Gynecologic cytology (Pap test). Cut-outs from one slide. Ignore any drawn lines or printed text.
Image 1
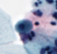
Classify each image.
Read as squamous metaplasia.
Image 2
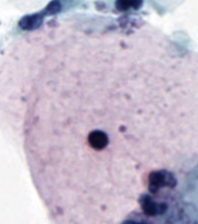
Read as superficial squamous cell(s).
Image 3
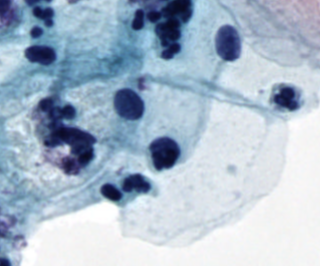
Seen here: intermediate squamous cell(s) (category: normal cellular component).